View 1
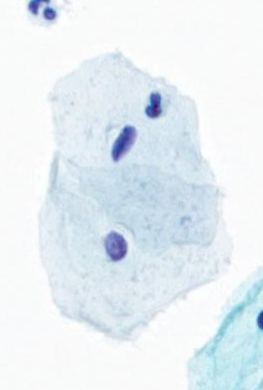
Papanicolaou-stained cervical cytology.
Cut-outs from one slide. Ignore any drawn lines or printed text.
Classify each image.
Read as intermediate squamous cell(s).
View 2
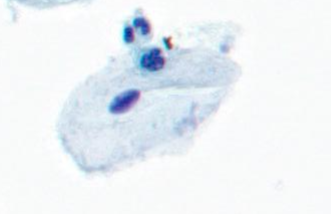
Superficial squamous cell(s).
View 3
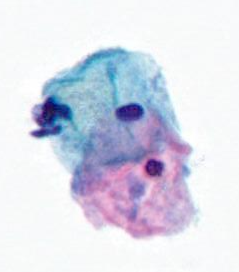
This shows Gardnerella vaginalis (shift in flora suggestive of bacterial vaginosis).
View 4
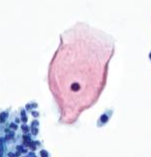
This shows superficial squamous cell(s).
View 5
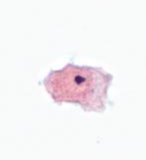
Read as superficial squamous cell(s).
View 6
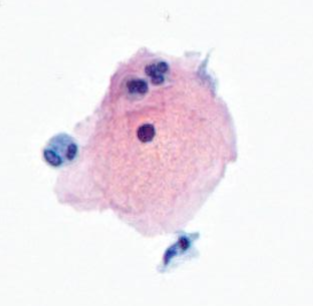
This shows superficial squamous cell(s).